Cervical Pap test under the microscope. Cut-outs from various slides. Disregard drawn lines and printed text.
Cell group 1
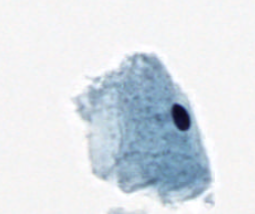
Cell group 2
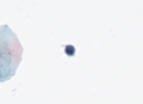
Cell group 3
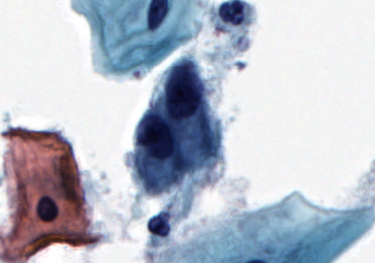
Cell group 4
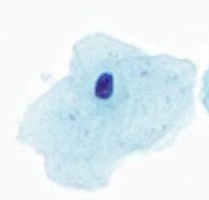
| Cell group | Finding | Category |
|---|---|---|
| 1 | Gardnerella vaginalis (shift in flora suggestive of bacterial vaginosis) | organism |
| 2 | Trichomonas vaginalis | organism |
| 3 | endocervical glandular cell(s) | normal cellular component |
| 4 | superficial squamous cell(s) | normal cellular component |